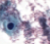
Pap test, light microscopy.
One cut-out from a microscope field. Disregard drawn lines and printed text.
{"finding": "squamous metaplasia", "category": "non-neoplastic finding"}